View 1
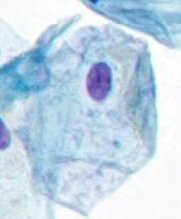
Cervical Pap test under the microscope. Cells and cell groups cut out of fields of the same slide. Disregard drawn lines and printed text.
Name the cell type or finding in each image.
ASC-US. Category: epithelial cell abnormality, squamous.
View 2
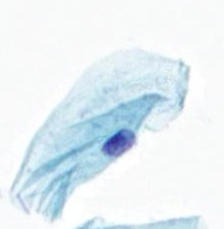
The finding here is ASC-US.
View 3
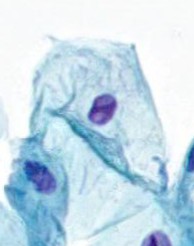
The finding here is low-grade squamous intraepithelial lesion (LSIL).
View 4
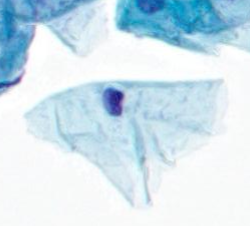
ASC-US.